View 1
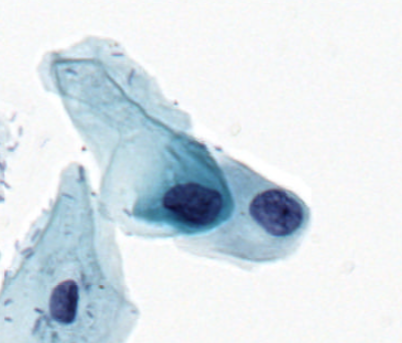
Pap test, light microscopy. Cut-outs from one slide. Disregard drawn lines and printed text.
{"finding": "LSIL", "category": "epithelial cell abnormality, squamous"}
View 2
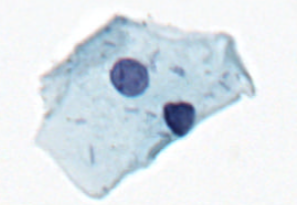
{"finding": "intermediate squamous cell(s)", "category": "normal cellular component"}
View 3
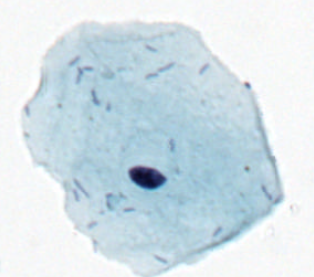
{"finding": "superficial squamous cell(s)", "category": "normal cellular component"}
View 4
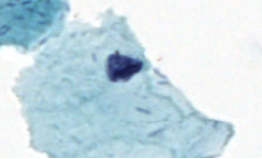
{"finding": "intermediate squamous cell(s)", "category": "normal cellular component"}
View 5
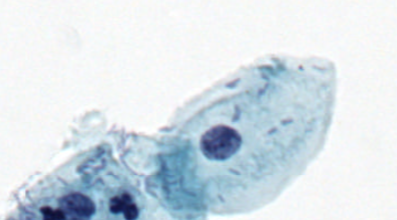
{"finding": "intermediate squamous cell(s)", "category": "normal cellular component"}
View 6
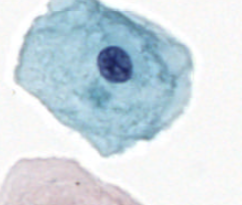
{"finding": "ASC-US", "category": "epithelial cell abnormality, squamous"}